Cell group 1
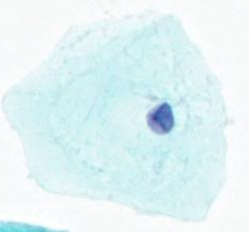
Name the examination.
Cervical Pap test under the microscope.
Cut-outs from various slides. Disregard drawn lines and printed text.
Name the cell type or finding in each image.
The finding here is intermediate squamous cell(s).
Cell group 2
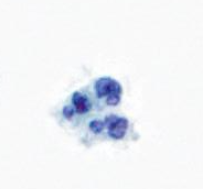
Interpretation: polymorphonuclear neutrophil(s).
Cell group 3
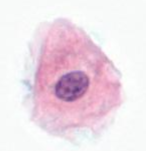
Read as keratotic change.